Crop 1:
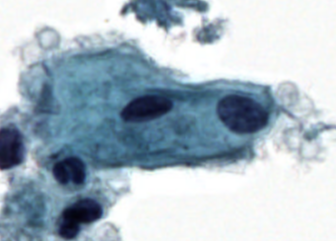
Cervical cytology, Papanicolaou stain.
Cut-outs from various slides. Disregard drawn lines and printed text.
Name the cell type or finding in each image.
The finding here is intermediate squamous cell(s).
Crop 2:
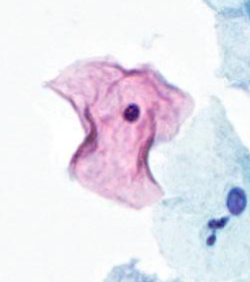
Seen here: superficial squamous cell(s) (category: normal cellular component).
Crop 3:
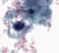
Read as squamous metaplasia.
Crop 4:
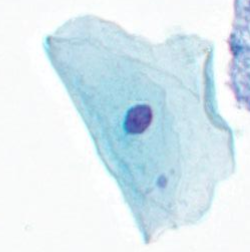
This shows intermediate squamous cell(s).
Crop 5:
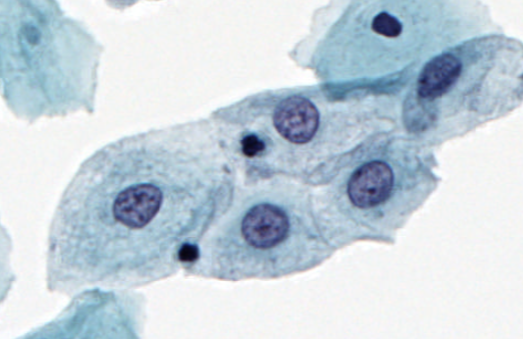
The finding here is squamous metaplasia.